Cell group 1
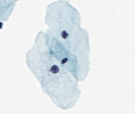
Cervical Pap test under the microscope.
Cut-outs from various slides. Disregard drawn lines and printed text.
Finding: intermediate squamous cell(s)
Category: normal cellular component
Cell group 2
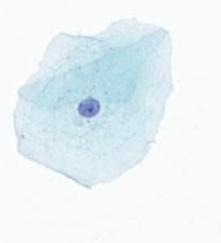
Finding: intermediate squamous cell(s)
Category: normal cellular component